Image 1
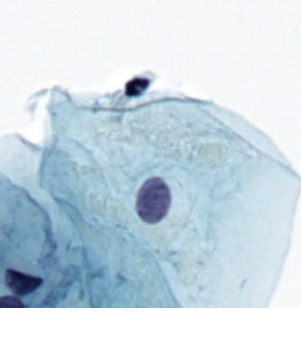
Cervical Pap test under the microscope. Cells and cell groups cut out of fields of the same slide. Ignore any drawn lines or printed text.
{"finding": "intermediate squamous cell(s)", "category": "normal cellular component"}
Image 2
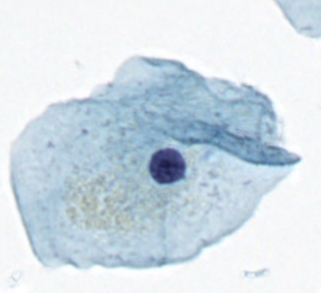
{"finding": "intermediate squamous cell(s)", "category": "normal cellular component"}
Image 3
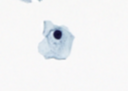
{"finding": "intermediate squamous cell(s)", "category": "normal cellular component"}
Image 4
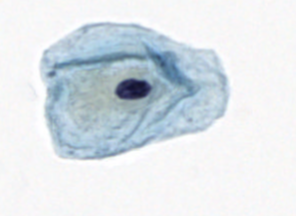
{"finding": "intermediate squamous cell(s)", "category": "normal cellular component"}